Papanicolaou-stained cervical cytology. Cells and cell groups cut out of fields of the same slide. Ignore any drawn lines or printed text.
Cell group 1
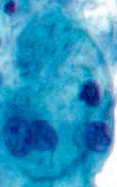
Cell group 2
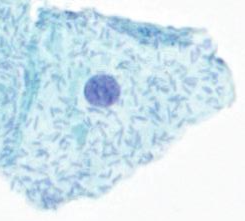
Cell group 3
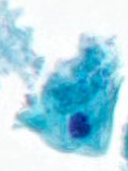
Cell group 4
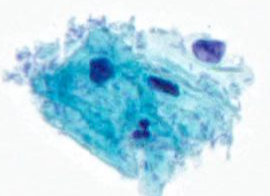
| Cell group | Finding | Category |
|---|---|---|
| 1 | superficial squamous cell(s) | normal cellular component |
| 2 | intermediate squamous cell(s) | normal cellular component |
| 3 | superficial squamous cell(s) | normal cellular component |
| 4 | superficial squamous cell(s) | normal cellular component |